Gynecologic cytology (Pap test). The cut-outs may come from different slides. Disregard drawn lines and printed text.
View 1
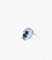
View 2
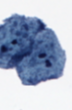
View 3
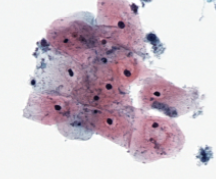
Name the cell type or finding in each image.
View 1: neutrophil(s)
View 2: Gardnerella vaginalis
View 3: superficial squamous cell(s)